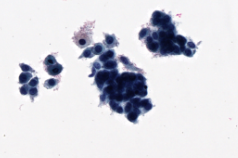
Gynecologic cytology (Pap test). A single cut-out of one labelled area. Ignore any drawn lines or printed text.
Squamous metaplasia.